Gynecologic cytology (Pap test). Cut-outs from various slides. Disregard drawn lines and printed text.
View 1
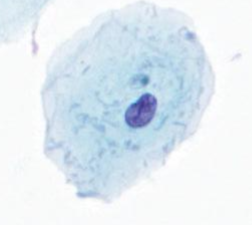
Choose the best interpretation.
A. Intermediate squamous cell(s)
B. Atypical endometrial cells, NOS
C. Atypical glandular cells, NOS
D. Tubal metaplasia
A. Intermediate squamous cell(s)
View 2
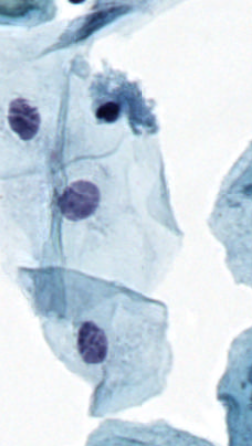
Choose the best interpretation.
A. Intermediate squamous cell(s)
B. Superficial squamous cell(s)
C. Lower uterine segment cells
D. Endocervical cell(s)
A. Intermediate squamous cell(s)